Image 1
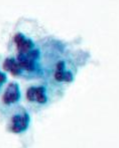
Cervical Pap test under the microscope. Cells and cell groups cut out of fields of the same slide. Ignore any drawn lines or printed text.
{"finding": "neutrophil(s)"}
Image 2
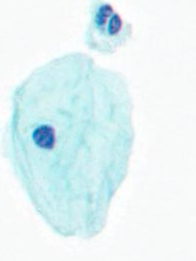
{"finding": "intermediate squamous cell(s)", "category": "normal cellular component"}
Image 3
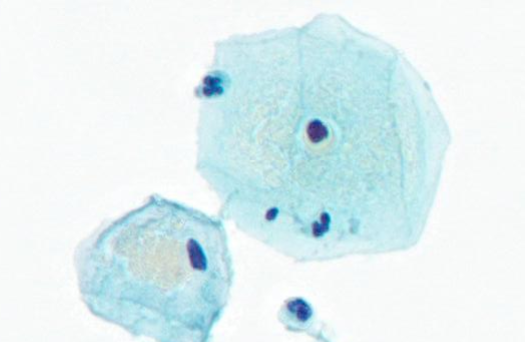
{"finding": "superficial squamous cell(s)", "category": "normal cellular component"}